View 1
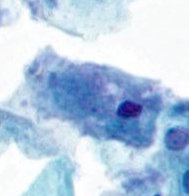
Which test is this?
Papanicolaou-stained cervical cytology.
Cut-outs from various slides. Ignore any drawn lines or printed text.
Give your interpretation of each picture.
Seen here: shift in flora suggestive of bacterial vaginosis (category: organism).
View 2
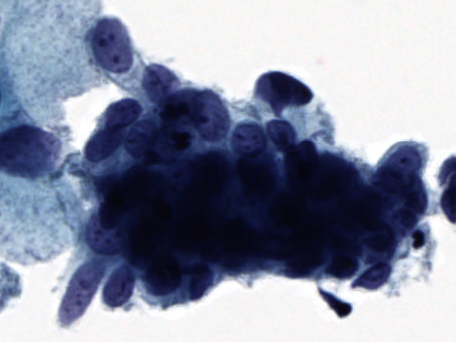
This shows HSIL.
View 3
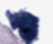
Shift in flora suggestive of bacterial vaginosis. Category: organism.
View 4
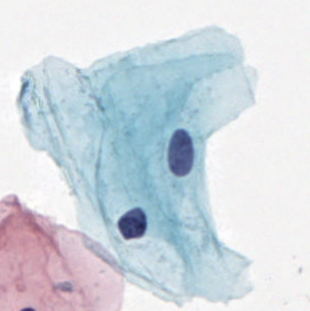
Read as intermediate squamous cell(s).
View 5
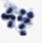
Interpretation: lymphocyte(s).
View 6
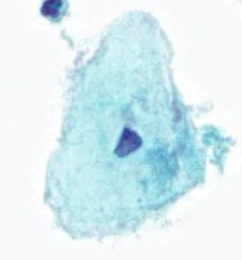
Intermediate squamous cell(s).
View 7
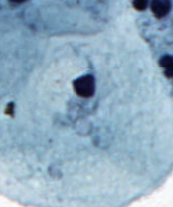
Seen here: intermediate squamous cell(s) (category: normal cellular component).
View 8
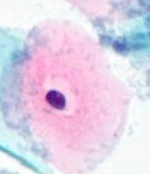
Seen here: superficial squamous cell(s) (category: normal cellular component).